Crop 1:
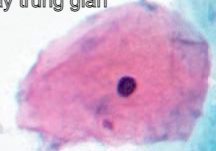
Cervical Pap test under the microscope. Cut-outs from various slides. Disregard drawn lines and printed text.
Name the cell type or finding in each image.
This shows superficial squamous cell(s).
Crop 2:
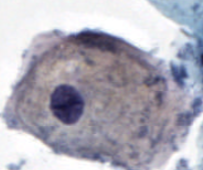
Keratotic change. Category: non-neoplastic finding.
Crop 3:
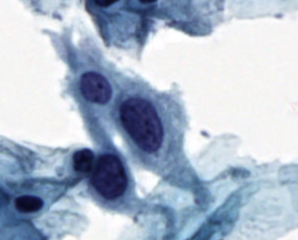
Interpretation: squamous metaplasia.
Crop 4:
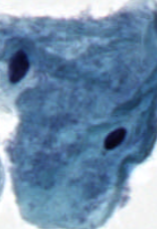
Read as superficial squamous cell(s).
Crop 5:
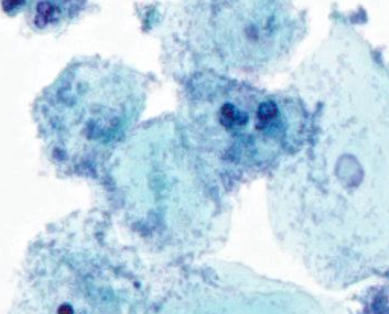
Interpretation: Gardnerella vaginalis.